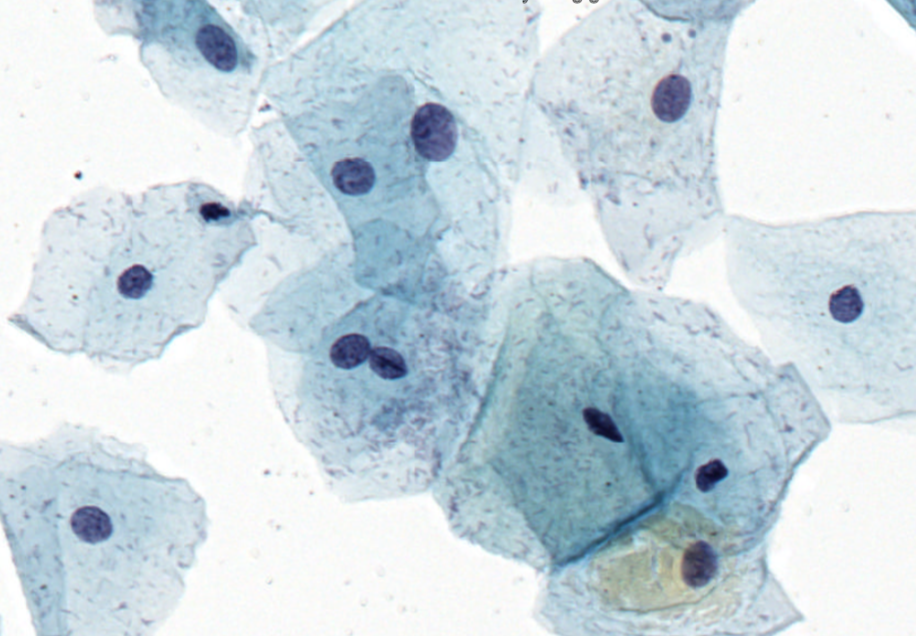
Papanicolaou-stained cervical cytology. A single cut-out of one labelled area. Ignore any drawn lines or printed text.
Intermediate squamous cell(s).